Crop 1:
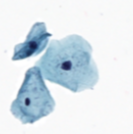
Pap test, light microscopy.
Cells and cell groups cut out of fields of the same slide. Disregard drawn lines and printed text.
Interpretation: intermediate squamous cell(s).
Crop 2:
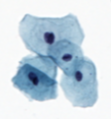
This shows intermediate squamous cell(s).
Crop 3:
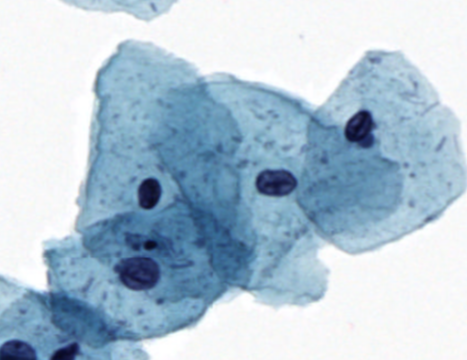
Intermediate squamous cell(s). Category: normal cellular component.